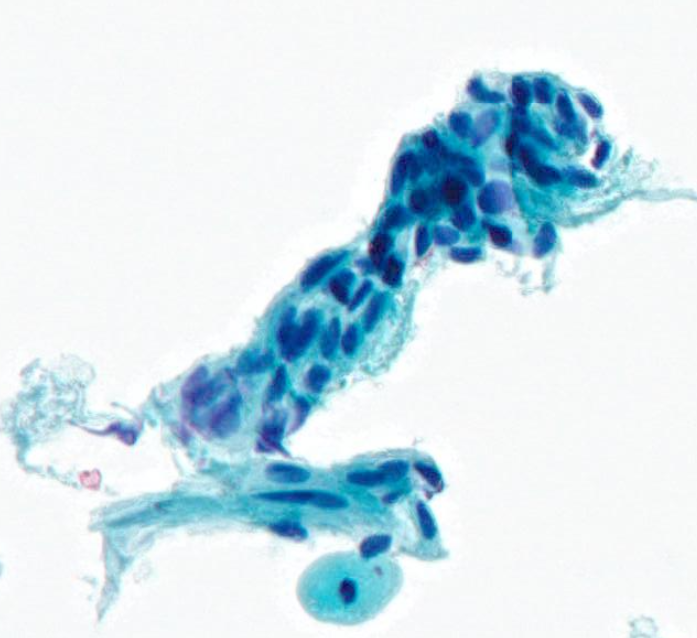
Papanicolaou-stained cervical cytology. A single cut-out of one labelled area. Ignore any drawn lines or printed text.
{"finding": "squamous metaplasia", "category": "non-neoplastic finding"}